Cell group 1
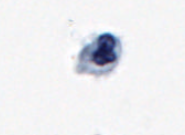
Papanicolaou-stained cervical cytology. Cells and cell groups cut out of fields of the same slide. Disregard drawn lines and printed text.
{"finding": "neutrophil(s)"}
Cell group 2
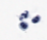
{"finding": "neutrophil(s)"}